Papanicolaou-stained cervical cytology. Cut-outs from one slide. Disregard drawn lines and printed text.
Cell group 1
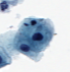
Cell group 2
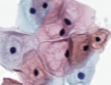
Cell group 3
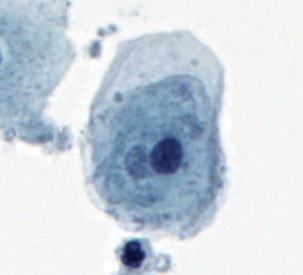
Cell group 1: squamous cell(s) with repair
Cell group 2: superficial squamous cell(s)
Cell group 3: Gardnerella vaginalis